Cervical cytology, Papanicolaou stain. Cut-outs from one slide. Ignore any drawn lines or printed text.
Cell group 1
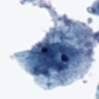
The finding here is shift in flora suggestive of bacterial vaginosis.
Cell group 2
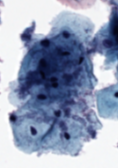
This shows shift in flora suggestive of bacterial vaginosis.
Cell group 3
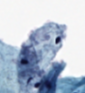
This shows shift in flora suggestive of bacterial vaginosis.
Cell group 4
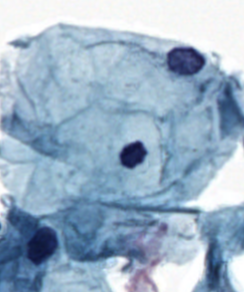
Superficial squamous cell(s).